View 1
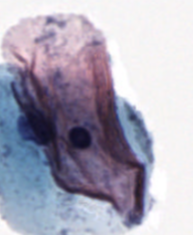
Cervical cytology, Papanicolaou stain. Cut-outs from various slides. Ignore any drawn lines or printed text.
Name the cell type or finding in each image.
Read as superficial squamous cell(s).
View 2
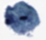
The finding here is Gardnerella vaginalis.
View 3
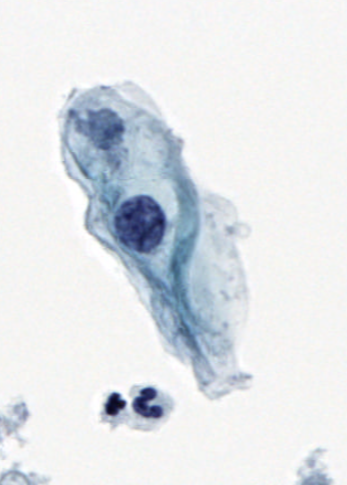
Seen here: squamous cell(s) with repair (category: non-neoplastic finding).
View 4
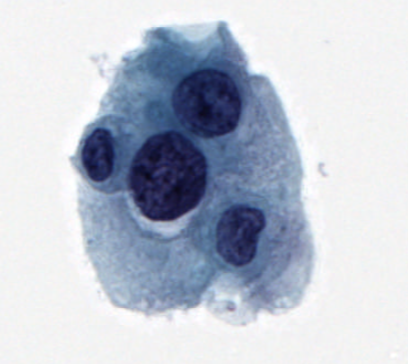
Atypical squamous cells, cannot exclude HSIL (ASC-H).
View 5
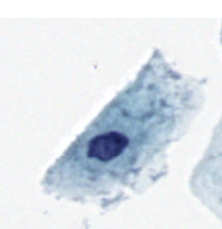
Superficial squamous cell(s). Category: normal cellular component.